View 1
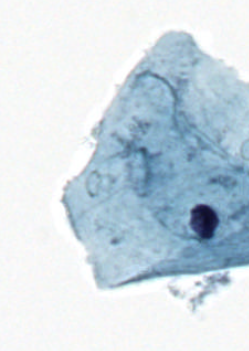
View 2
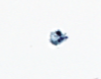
Cervical cytology, Papanicolaou stain.
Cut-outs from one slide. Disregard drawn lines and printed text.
View 1: superficial squamous cell(s)
View 2: neutrophil(s)